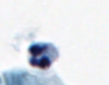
Gynecologic cytology (Pap test).
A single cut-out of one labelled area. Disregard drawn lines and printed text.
Interpretation: neutrophil(s).